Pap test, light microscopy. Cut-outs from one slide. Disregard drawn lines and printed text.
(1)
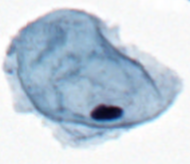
Seen here: superficial squamous cell(s) (category: normal cellular component).
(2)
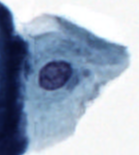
Interpretation: intermediate squamous cell(s).
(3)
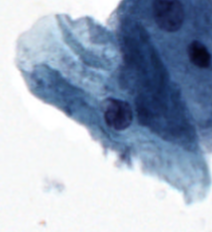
Intermediate squamous cell(s). Category: normal cellular component.
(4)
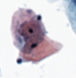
Superficial squamous cell(s).
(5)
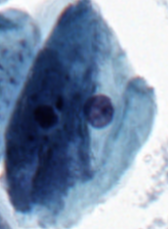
Read as intermediate squamous cell(s).